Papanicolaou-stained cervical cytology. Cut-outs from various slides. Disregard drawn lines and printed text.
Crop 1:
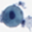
Seen here: parabasal cell(s) (category: normal cellular component).
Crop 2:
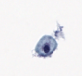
Read as parabasal cell(s).